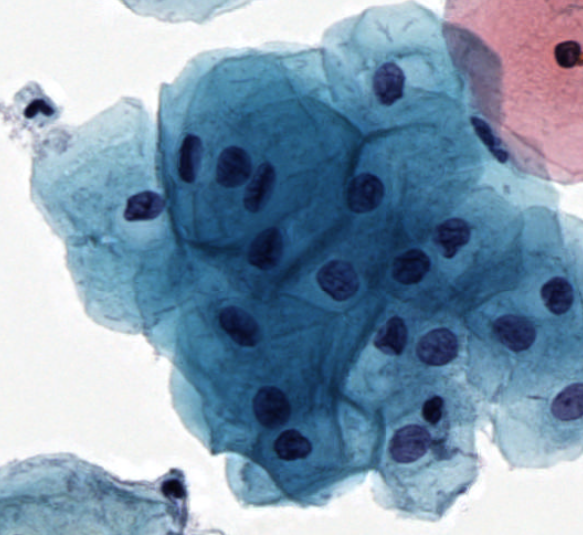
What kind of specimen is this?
Gynecologic cytology (Pap test).
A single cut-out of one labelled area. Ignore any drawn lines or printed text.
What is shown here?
Atypical squamous cells of undetermined significance (ASC-US). Category: epithelial cell abnormality, squamous.